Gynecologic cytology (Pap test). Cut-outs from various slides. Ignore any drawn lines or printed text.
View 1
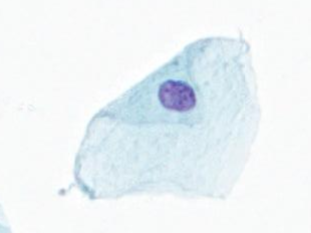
Finding: intermediate squamous cell(s)
Category: normal cellular component
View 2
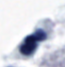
Finding: polymorphonuclear neutrophil(s)
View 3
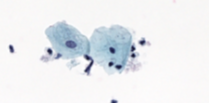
Finding: intermediate squamous cell(s)
Category: normal cellular component
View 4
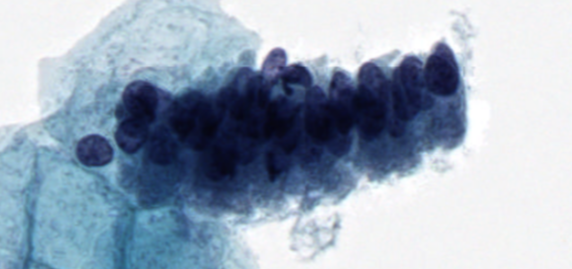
Finding: endocervical cell(s)
Category: normal cellular component
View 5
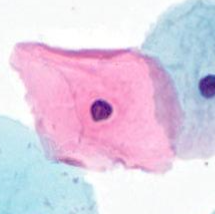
Finding: superficial squamous cell(s)
Category: normal cellular component
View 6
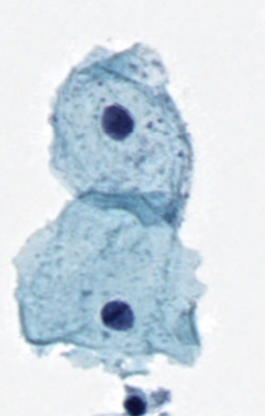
Finding: intermediate squamous cell(s)
Category: normal cellular component